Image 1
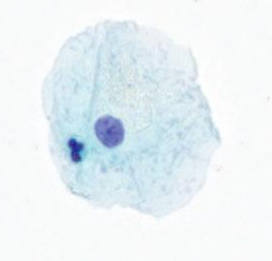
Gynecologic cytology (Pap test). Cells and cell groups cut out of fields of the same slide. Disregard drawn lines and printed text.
Read as intermediate squamous cell(s).
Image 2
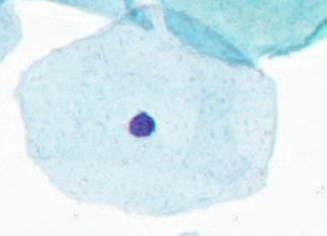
Superficial squamous cell(s). Category: normal cellular component.
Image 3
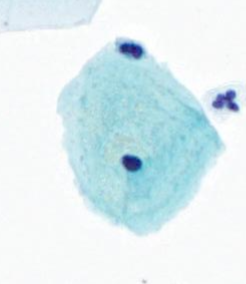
Seen here: superficial squamous cell(s) (category: normal cellular component).
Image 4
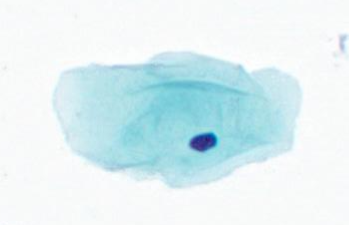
Interpretation: superficial squamous cell(s).